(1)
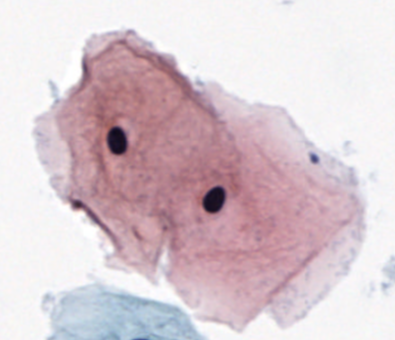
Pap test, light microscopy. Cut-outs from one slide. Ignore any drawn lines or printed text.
Finding: superficial squamous cell(s)
Category: normal cellular component
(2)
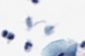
Finding: Trichomonas vaginalis
Category: organism